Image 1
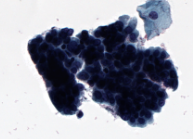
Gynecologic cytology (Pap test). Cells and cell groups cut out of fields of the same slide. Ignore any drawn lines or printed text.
Atypical endocervical cells, not otherwise specified. Category: epithelial cell abnormality, glandular.
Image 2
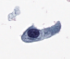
This shows endocervical glandular cell(s).